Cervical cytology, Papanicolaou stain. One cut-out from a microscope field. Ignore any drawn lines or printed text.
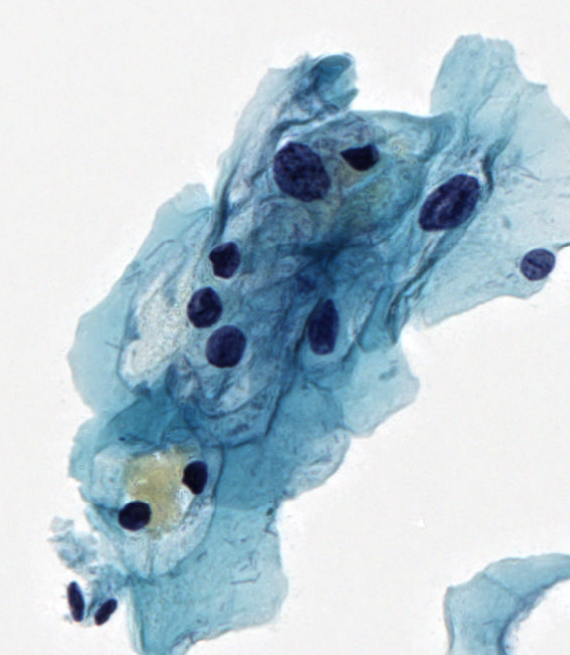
{"finding": "LSIL", "category": "epithelial cell abnormality, squamous"}